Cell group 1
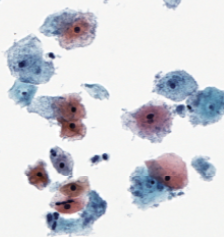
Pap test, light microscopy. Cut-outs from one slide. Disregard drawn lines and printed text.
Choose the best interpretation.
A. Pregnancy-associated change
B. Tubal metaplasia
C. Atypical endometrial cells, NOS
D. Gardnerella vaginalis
D. Gardnerella vaginalis
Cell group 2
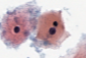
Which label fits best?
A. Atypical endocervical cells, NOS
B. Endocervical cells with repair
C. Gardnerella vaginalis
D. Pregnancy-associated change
C. Gardnerella vaginalis